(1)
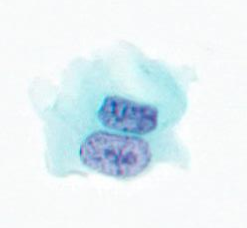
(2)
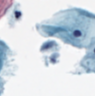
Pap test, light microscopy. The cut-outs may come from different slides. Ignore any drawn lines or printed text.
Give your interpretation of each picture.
Image 1: atypical squamous cells, cannot exclude HSIL (ASC-H)
Image 2: Trichomonas vaginalis